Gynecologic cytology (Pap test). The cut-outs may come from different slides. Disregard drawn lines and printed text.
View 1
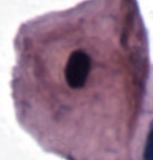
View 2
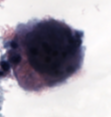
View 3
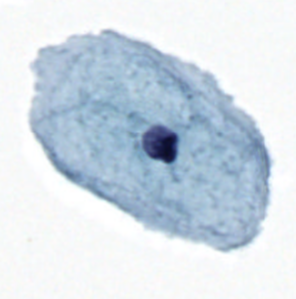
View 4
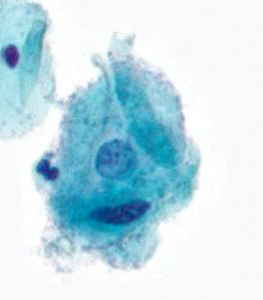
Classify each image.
View 1: superficial squamous cell(s)
View 2: shift in flora suggestive of bacterial vaginosis
View 3: intermediate squamous cell(s)
View 4: squamous metaplasia